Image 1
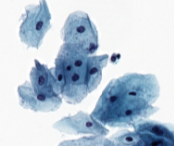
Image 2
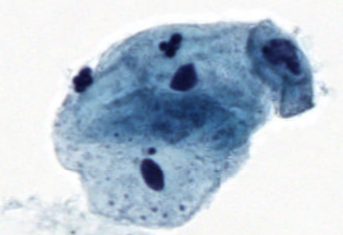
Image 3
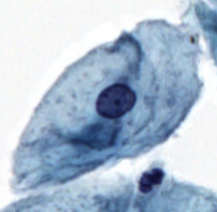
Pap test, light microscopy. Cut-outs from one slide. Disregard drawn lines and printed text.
Image 1: intermediate squamous cell(s)
Image 2: superficial squamous cell(s)
Image 3: intermediate squamous cell(s)